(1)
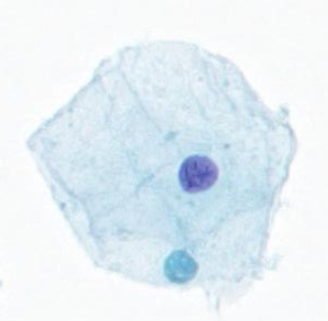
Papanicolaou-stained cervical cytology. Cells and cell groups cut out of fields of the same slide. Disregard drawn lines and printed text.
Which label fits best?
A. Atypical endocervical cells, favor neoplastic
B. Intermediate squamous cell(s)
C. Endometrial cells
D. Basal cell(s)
B. Intermediate squamous cell(s)
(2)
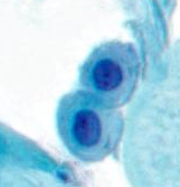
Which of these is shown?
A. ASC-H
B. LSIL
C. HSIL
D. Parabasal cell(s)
D. Parabasal cell(s)